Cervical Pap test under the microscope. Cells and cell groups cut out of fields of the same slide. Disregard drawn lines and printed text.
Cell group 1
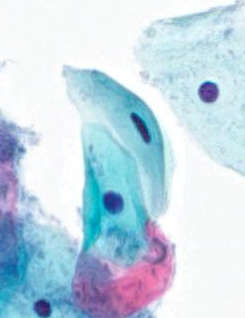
The finding here is superficial squamous cell(s).
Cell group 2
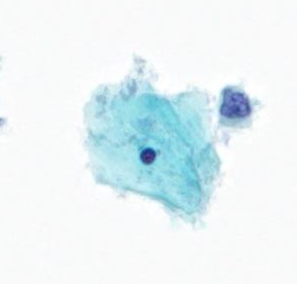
Superficial squamous cell(s).
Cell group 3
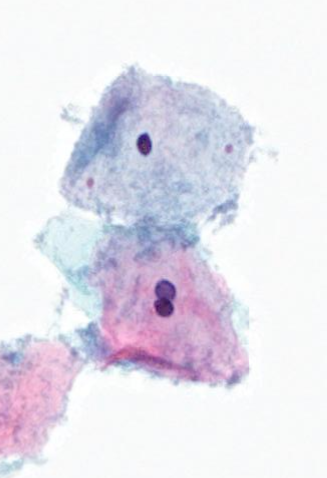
Gardnerella vaginalis. Category: organism.
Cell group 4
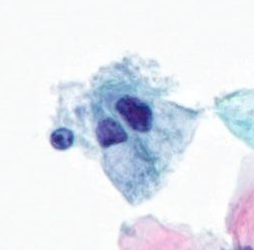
Endocervical cell(s). Category: normal cellular component.
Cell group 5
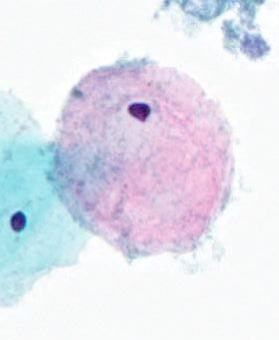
The finding here is superficial squamous cell(s).
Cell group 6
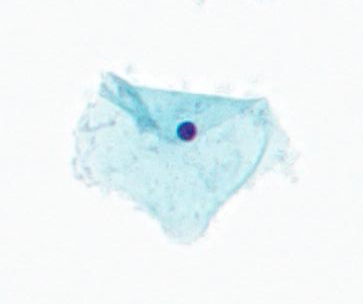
Interpretation: superficial squamous cell(s).